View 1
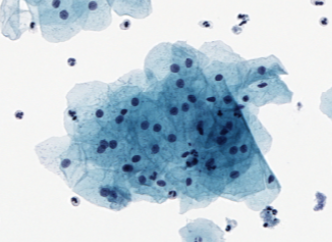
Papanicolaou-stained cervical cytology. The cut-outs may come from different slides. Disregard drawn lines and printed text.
This shows intermediate squamous cell(s).
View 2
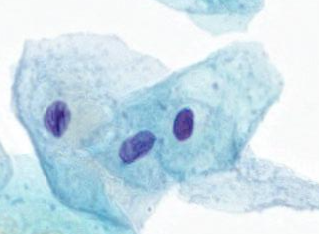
The finding here is intermediate squamous cell(s).
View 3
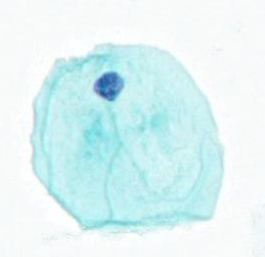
Interpretation: intermediate squamous cell(s).
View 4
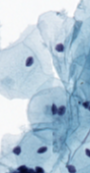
Superficial squamous cell(s). Category: normal cellular component.
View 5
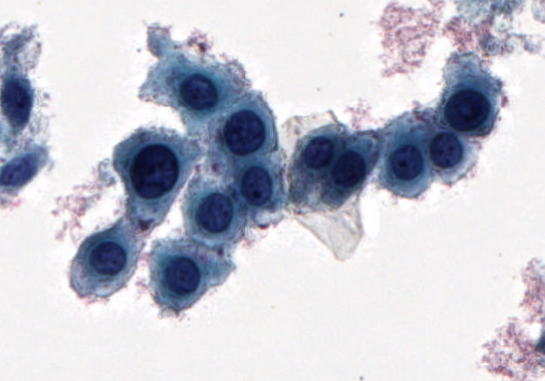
This shows squamous cell carcinoma (SCC).
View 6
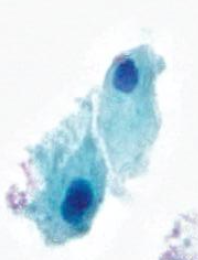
This shows squamous metaplasia.